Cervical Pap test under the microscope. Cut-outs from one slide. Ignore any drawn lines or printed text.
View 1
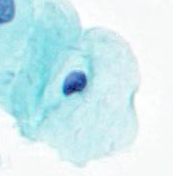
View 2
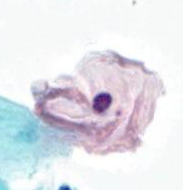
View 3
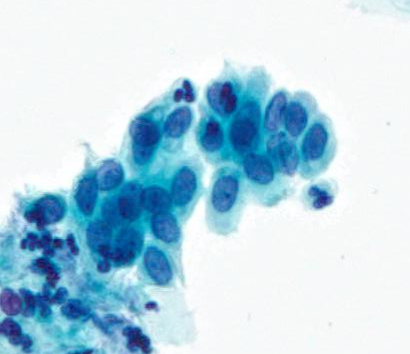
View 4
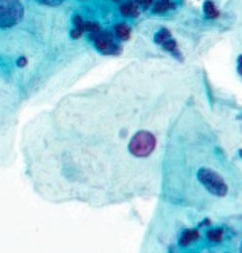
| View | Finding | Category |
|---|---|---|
| 1 | atypical squamous cells of undetermined significance (ASC-US) | epithelial cell abnormality, squamous |
| 2 | superficial squamous cell(s) | normal cellular component |
| 3 | squamous metaplasia | non-neoplastic finding |
| 4 | superficial squamous cell(s) | normal cellular component |